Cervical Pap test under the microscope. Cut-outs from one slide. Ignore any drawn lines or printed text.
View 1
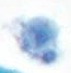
{"finding": "Trichomonas vaginalis", "category": "organism"}
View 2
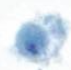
{"finding": "Trichomonas vaginalis", "category": "organism"}
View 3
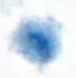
{"finding": "Trichomonas vaginalis", "category": "organism"}
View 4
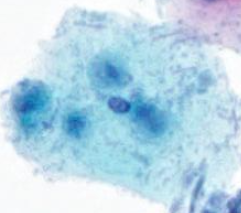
{"finding": "Trichomonas vaginalis", "category": "organism"}
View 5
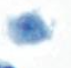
{"finding": "Trichomonas vaginalis", "category": "organism"}